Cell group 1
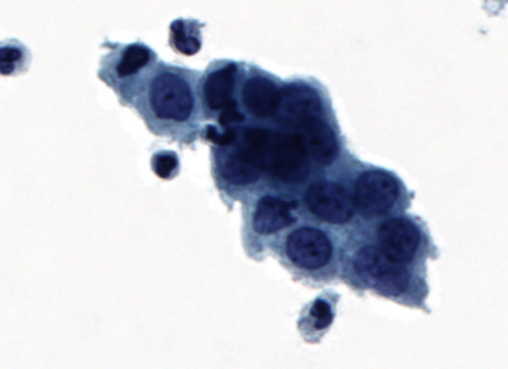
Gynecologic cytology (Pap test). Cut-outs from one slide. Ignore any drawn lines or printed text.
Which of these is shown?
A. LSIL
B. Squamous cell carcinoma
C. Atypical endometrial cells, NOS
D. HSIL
D. HSIL
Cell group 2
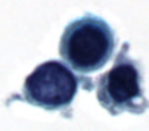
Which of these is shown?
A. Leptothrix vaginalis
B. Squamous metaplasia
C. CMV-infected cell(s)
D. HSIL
D. HSIL
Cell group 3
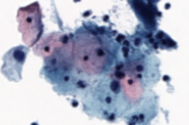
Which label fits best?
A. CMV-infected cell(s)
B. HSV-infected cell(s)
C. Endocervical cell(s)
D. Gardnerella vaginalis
D. Gardnerella vaginalis